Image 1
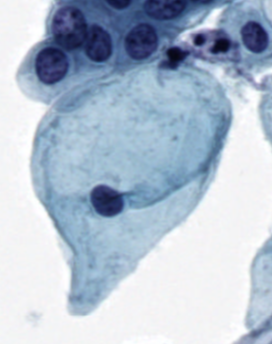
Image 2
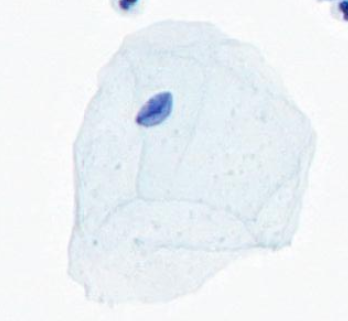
Papanicolaou-stained cervical cytology.
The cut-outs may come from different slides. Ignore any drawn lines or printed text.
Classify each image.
Image 1: intermediate squamous cell(s)
Image 2: intermediate squamous cell(s)